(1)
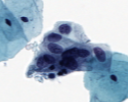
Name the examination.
Papanicolaou-stained cervical cytology.
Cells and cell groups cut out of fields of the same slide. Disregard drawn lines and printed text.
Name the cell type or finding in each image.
Atypical squamous cells, cannot exclude HSIL (ASC-H). Category: epithelial cell abnormality, squamous.
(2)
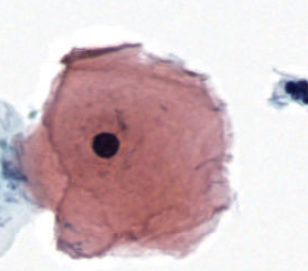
Superficial squamous cell(s).
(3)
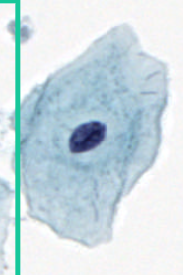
Intermediate squamous cell(s). Category: normal cellular component.
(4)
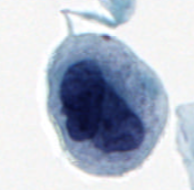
Read as atypical squamous cells, cannot exclude HSIL (ASC-H).
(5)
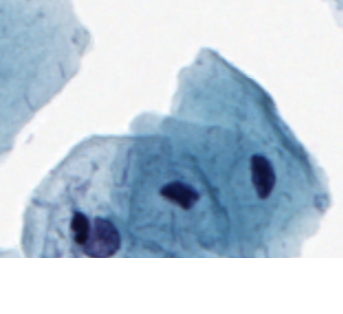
Intermediate squamous cell(s). Category: normal cellular component.
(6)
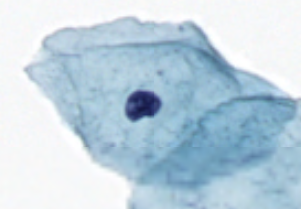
This shows intermediate squamous cell(s).
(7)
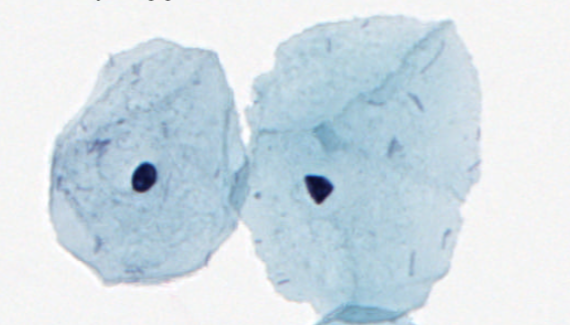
This shows superficial squamous cell(s).
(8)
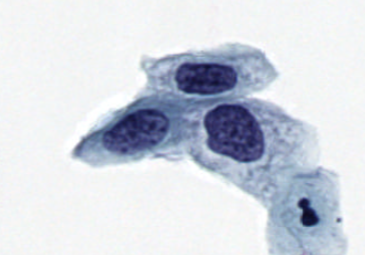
Read as atypical squamous cells, cannot exclude HSIL (ASC-H).